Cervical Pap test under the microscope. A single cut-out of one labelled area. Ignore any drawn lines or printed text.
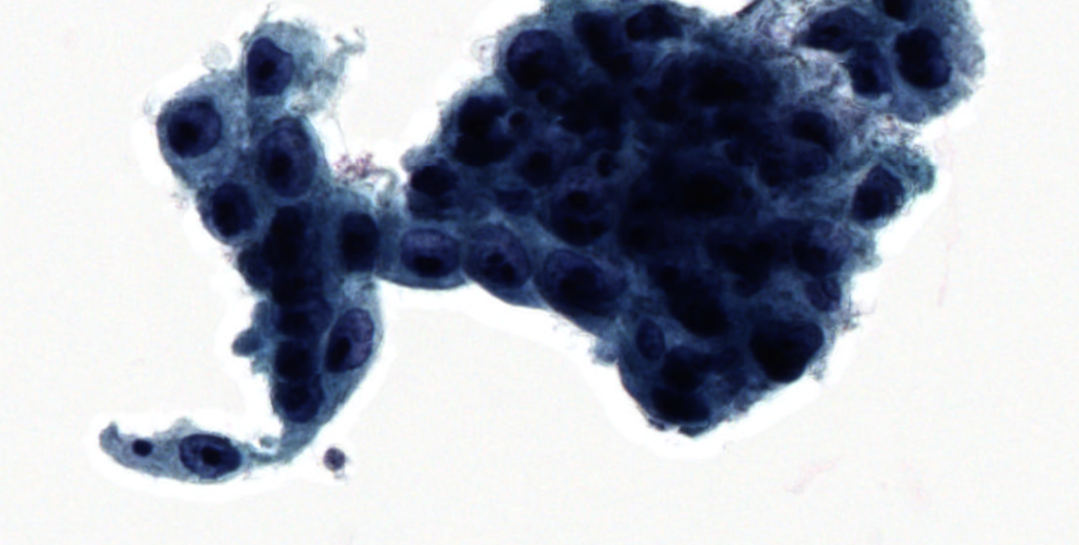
Seen here: endocervical cell(s) (category: normal cellular component).